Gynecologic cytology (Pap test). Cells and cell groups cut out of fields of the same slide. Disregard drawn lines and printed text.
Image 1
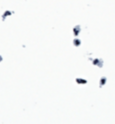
This shows neutrophil(s).
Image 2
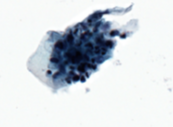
This shows neutrophil(s).
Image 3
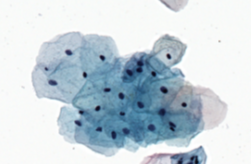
Seen here: intermediate squamous cell(s) (category: normal cellular component).
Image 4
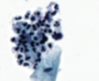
Read as neutrophil(s).
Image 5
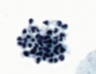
Neutrophil(s).